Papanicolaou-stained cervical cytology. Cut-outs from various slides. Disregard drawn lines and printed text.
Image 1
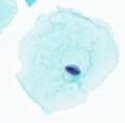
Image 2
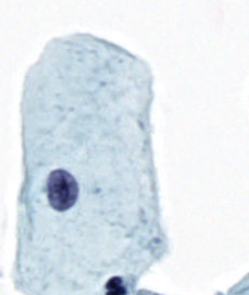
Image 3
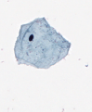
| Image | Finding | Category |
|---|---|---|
| 1 | superficial squamous cell(s) | normal cellular component |
| 2 | intermediate squamous cell(s) | normal cellular component |
| 3 | intermediate squamous cell(s) | normal cellular component |